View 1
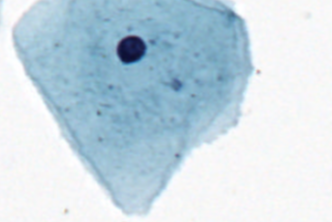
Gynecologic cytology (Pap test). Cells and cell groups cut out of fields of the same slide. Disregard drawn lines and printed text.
{"finding": "superficial squamous cell(s)", "category": "normal cellular component"}
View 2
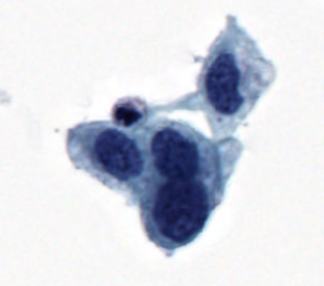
{"finding": "HSIL", "category": "epithelial cell abnormality, squamous"}
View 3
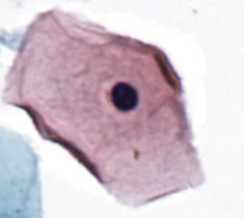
{"finding": "intermediate squamous cell(s)", "category": "normal cellular component"}
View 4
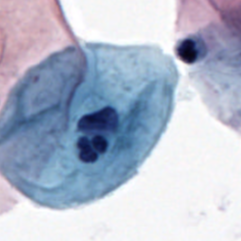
{"finding": "intermediate squamous cell(s)", "category": "normal cellular component"}